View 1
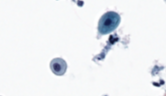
Cervical cytology, Papanicolaou stain.
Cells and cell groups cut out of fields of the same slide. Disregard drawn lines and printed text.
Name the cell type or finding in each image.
Seen here: parabasal cell(s) (category: normal cellular component).
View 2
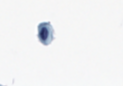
Interpretation: LSIL.
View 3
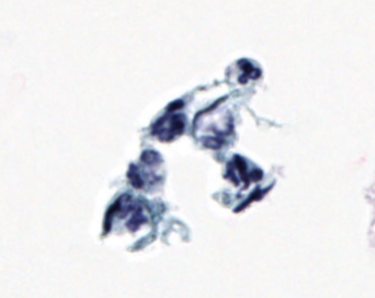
The finding here is neutrophil(s).
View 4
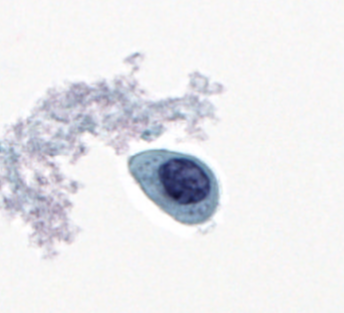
Seen here: high-grade squamous intraepithelial lesion (HSIL) (category: epithelial cell abnormality, squamous).
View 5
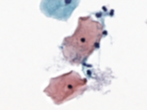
Read as superficial squamous cell(s).
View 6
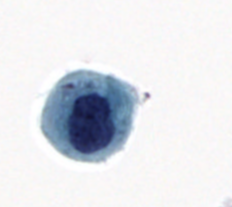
High-grade squamous intraepithelial lesion (HSIL). Category: epithelial cell abnormality, squamous.